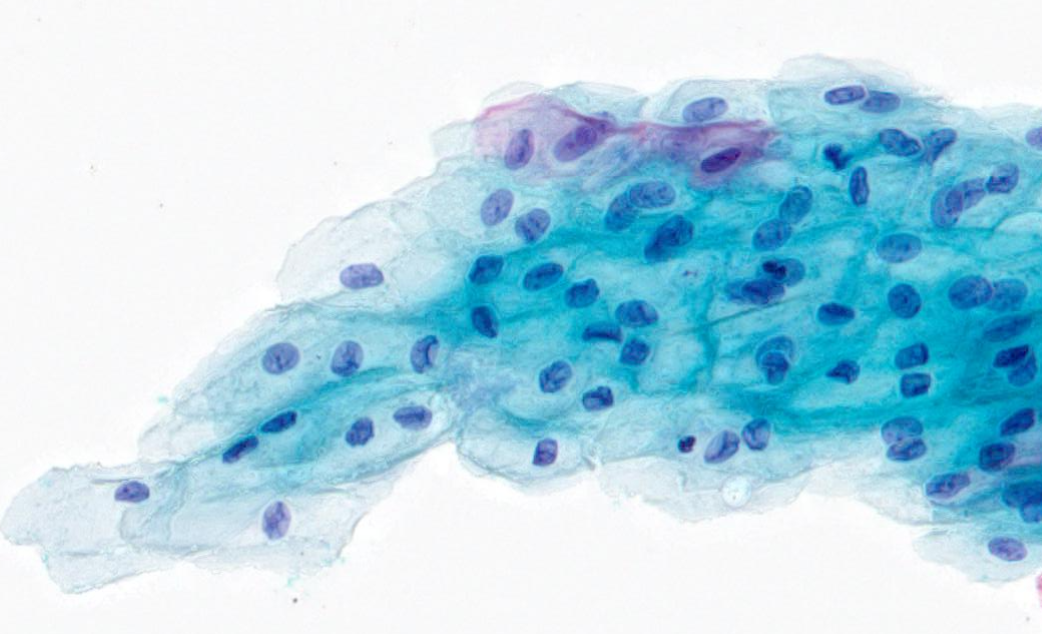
Cervical Pap test under the microscope.
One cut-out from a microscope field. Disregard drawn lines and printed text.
Read as intermediate squamous cell(s).